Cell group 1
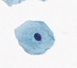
Cervical cytology, Papanicolaou stain.
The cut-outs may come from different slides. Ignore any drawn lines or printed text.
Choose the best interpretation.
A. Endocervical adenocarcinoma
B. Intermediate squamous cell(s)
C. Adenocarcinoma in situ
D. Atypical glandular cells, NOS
B. Intermediate squamous cell(s)
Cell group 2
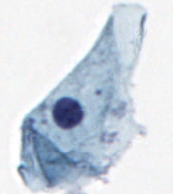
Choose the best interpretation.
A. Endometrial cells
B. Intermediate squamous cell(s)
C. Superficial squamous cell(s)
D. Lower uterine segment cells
B. Intermediate squamous cell(s)
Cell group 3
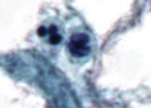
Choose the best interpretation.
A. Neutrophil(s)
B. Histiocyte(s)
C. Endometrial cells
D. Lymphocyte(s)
A. Neutrophil(s)